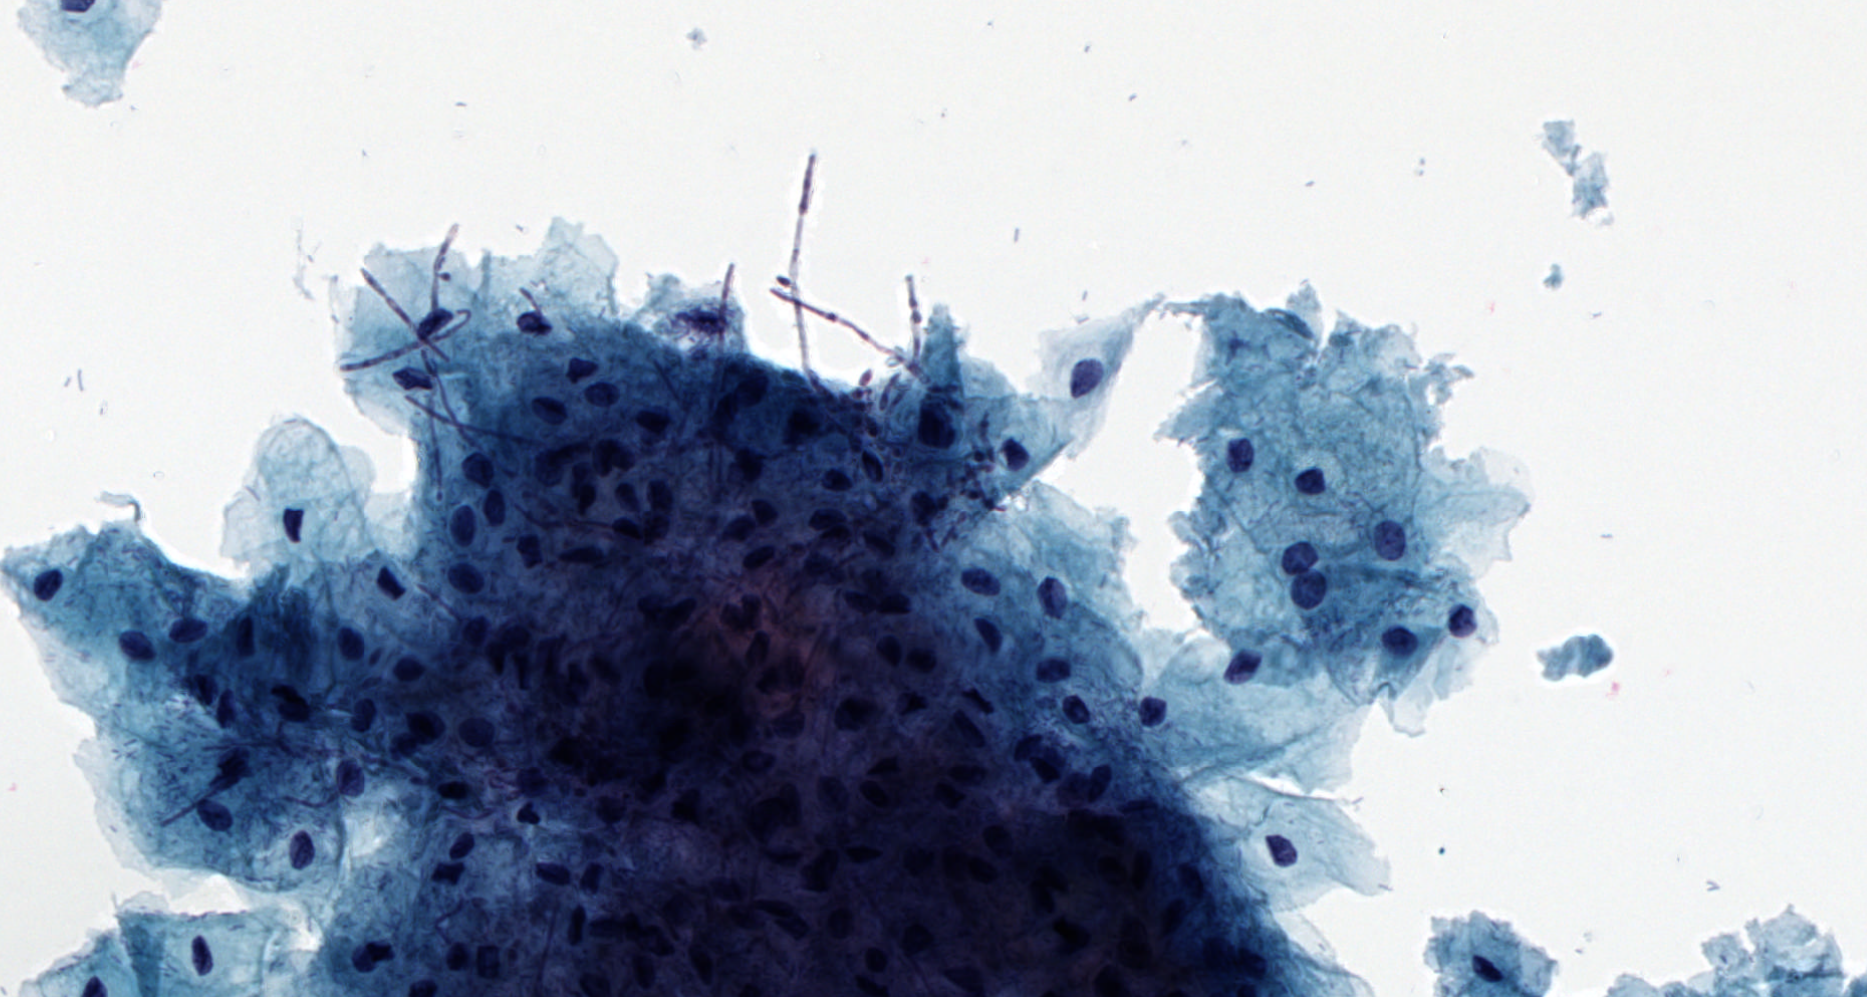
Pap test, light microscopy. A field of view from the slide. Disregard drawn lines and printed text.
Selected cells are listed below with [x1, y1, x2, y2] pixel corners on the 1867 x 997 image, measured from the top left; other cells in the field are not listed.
Fungal organisms morphologically consistent with Candida spp. at [196, 113, 1156, 756]